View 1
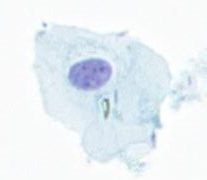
Cervical cytology, Papanicolaou stain.
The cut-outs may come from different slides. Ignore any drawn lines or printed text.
Finding: intermediate squamous cell(s)
Category: normal cellular component
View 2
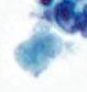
Finding: Trichomonas vaginalis
Category: organism
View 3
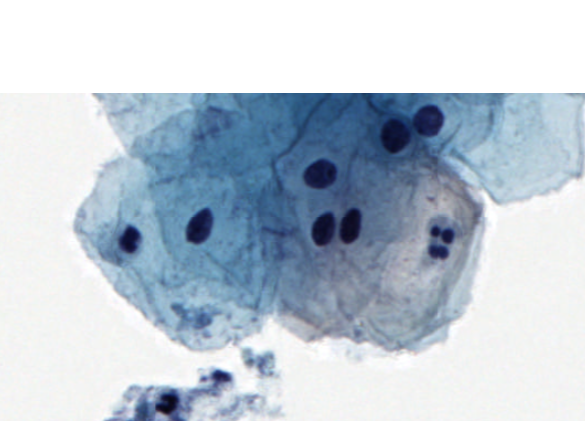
Finding: intermediate squamous cell(s)
Category: normal cellular component
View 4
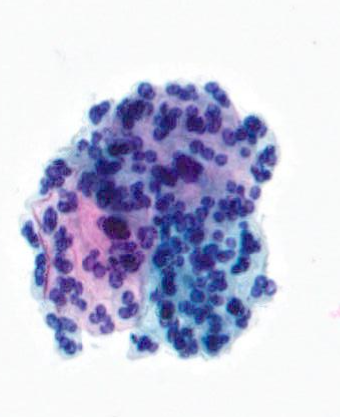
Finding: neutrophil(s)
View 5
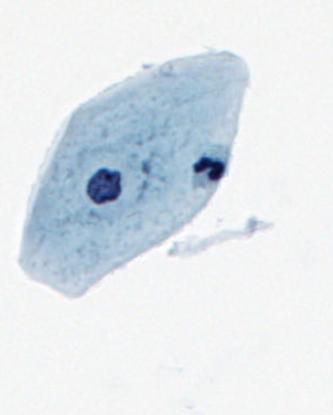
Finding: intermediate squamous cell(s)
Category: normal cellular component
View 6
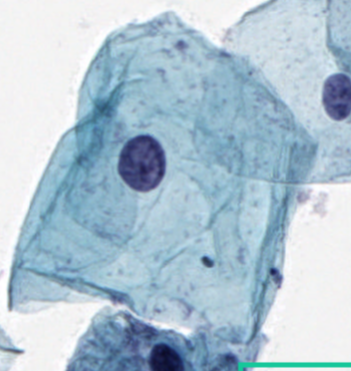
Finding: intermediate squamous cell(s)
Category: normal cellular component
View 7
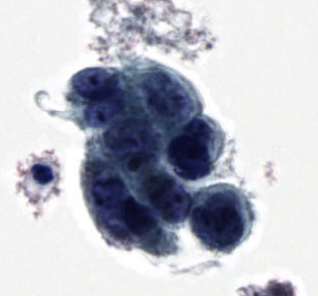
Finding: HSIL
Category: epithelial cell abnormality, squamous
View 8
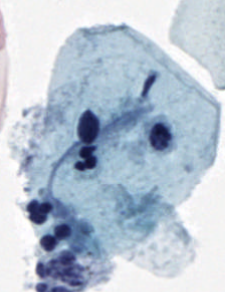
Finding: intermediate squamous cell(s)
Category: normal cellular component